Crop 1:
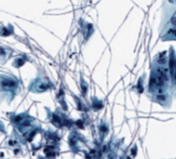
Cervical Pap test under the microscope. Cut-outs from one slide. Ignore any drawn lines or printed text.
Finding: fungal organisms morphologically consistent with Candida spp.
Category: organism
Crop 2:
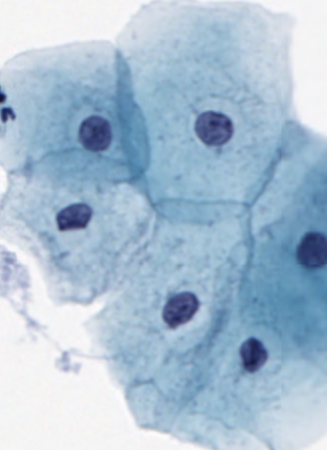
Finding: intermediate squamous cell(s)
Category: normal cellular component
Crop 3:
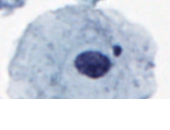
Finding: intermediate squamous cell(s)
Category: normal cellular component
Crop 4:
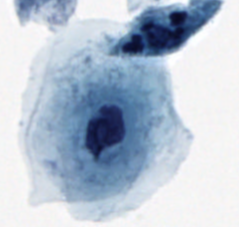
Finding: intermediate squamous cell(s)
Category: normal cellular component
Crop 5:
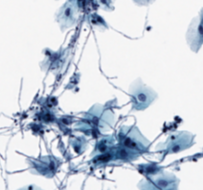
Finding: fungal organisms morphologically consistent with Candida spp.
Category: organism